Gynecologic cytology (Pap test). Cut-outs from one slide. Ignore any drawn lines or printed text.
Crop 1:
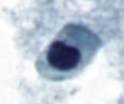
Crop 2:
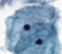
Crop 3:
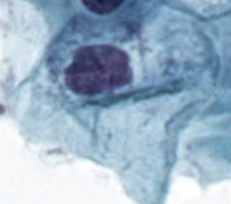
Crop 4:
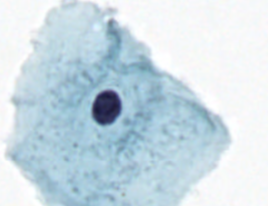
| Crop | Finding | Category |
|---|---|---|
| 1 | endocervical cell(s) | normal cellular component |
| 2 | Gardnerella vaginalis (shift in flora suggestive of bacterial vaginosis) | organism |
| 3 | atypical squamous cells of undetermined significance (ASC-US) | epithelial cell abnormality, squamous |
| 4 | superficial squamous cell(s) | normal cellular component |